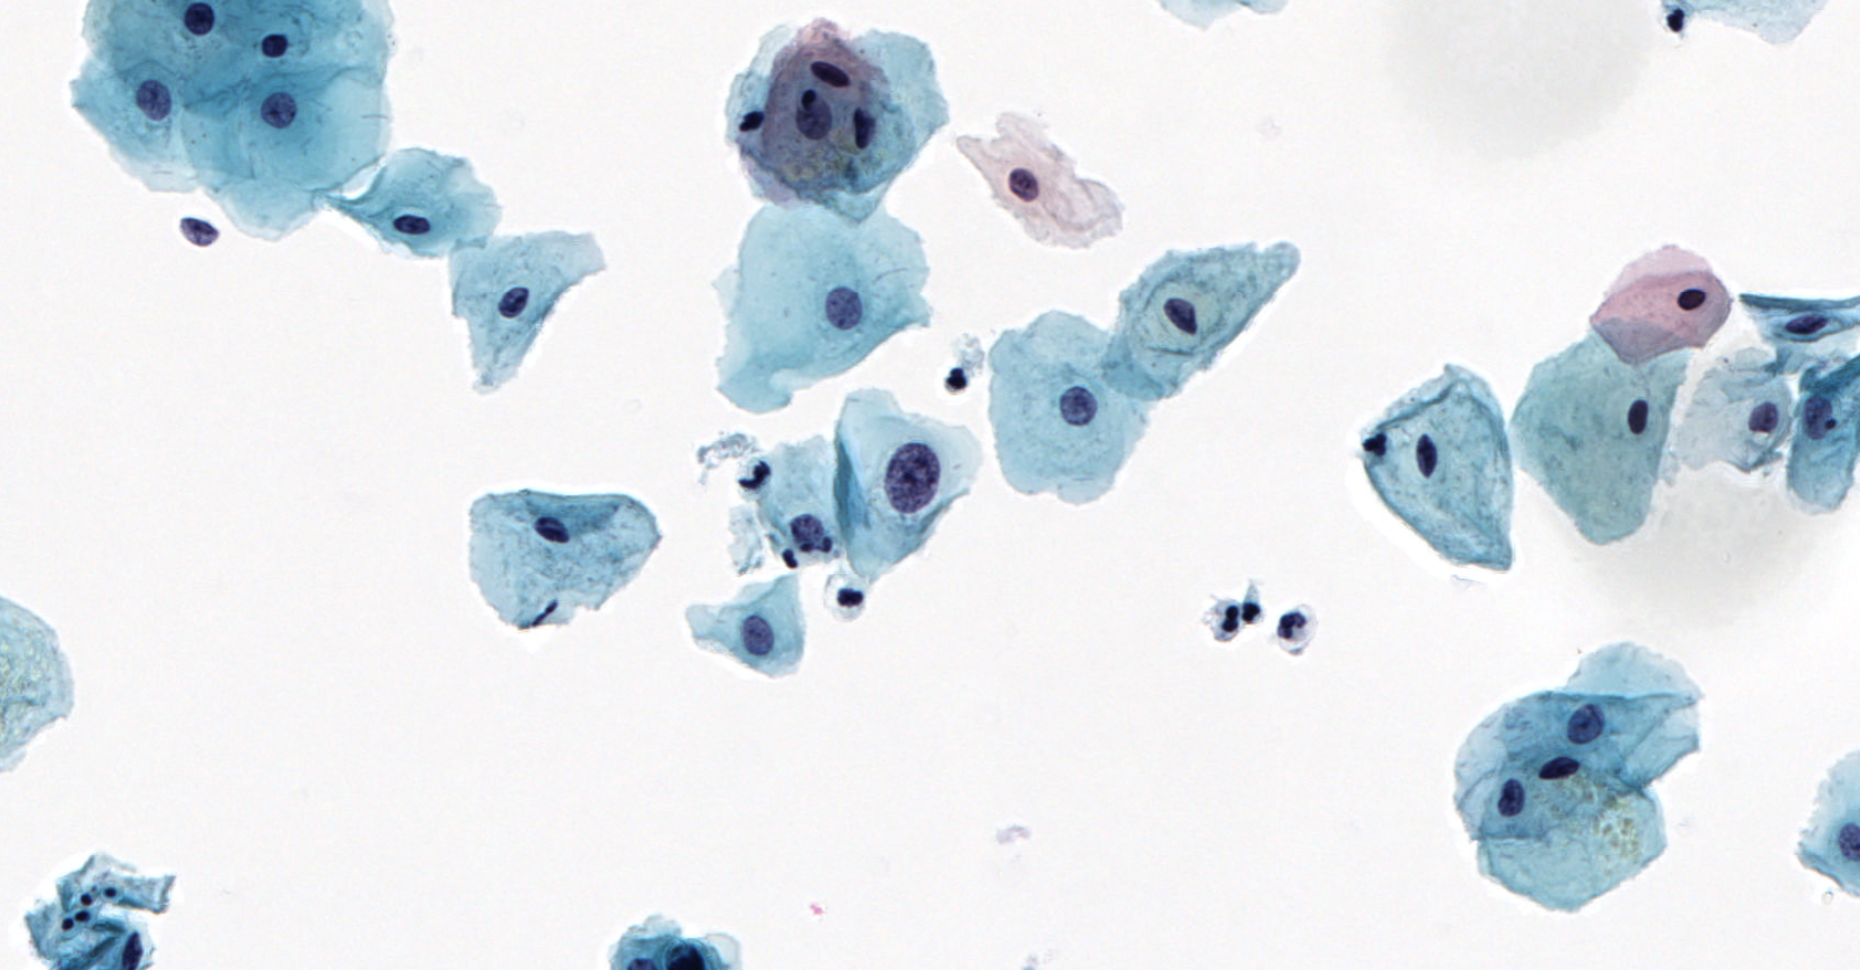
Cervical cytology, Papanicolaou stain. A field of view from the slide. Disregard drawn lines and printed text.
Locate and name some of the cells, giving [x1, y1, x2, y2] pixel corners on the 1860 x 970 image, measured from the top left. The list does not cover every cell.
- [409, 462, 736, 668]: intermediate squamous cell(s)
- [779, 383, 1054, 583]: LSIL
- [1412, 639, 1740, 910]: intermediate squamous cell(s)